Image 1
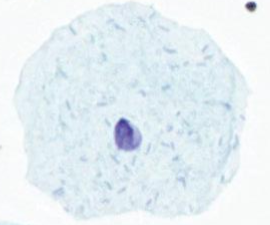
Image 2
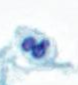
Cervical cytology, Papanicolaou stain.
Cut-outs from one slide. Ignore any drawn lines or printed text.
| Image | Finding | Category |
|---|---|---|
| 1 | intermediate squamous cell(s) | normal cellular component |
| 2 | polymorphonuclear neutrophil(s) | - |